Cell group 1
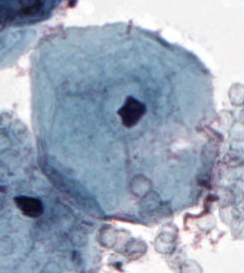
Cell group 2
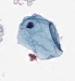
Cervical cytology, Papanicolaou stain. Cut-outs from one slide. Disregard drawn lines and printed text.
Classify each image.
Cell group 1: intermediate squamous cell(s)
Cell group 2: intermediate squamous cell(s)